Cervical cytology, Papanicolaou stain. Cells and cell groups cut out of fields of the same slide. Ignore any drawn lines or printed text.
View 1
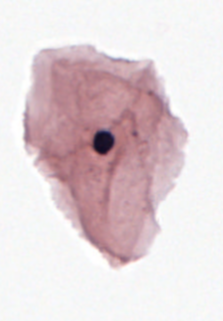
Read as superficial squamous cell(s).
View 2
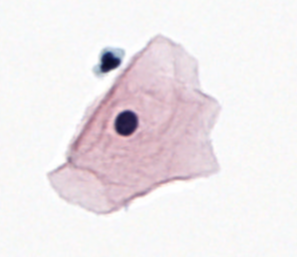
Superficial squamous cell(s).
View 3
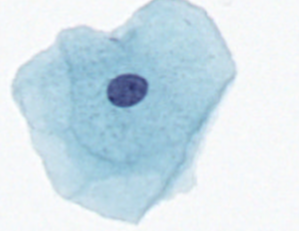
Read as intermediate squamous cell(s).
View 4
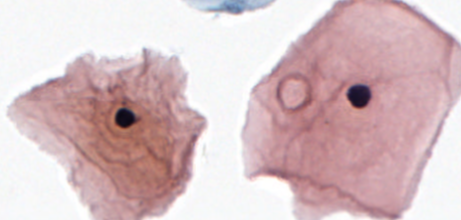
Read as superficial squamous cell(s).
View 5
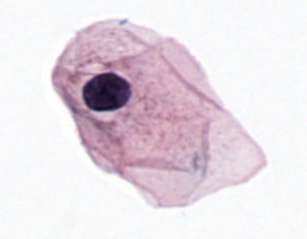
Seen here: atypical squamous cells of undetermined significance (ASC-US) (category: epithelial cell abnormality, squamous).